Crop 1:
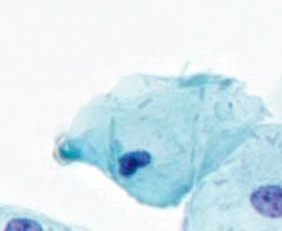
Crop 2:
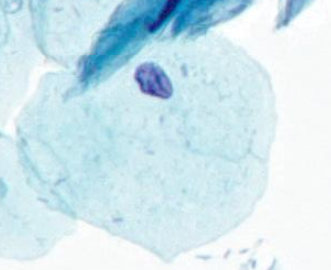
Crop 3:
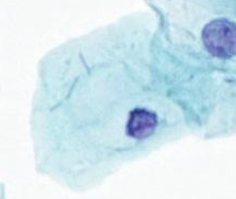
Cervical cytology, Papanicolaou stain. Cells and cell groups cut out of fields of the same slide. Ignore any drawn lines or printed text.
{"crop_1": "superficial squamous cell(s)", "crop_2": "superficial squamous cell(s)", "crop_3": "superficial squamous cell(s)"}